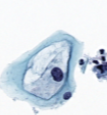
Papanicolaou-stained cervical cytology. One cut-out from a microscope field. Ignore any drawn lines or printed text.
Interpretation: LSIL.